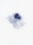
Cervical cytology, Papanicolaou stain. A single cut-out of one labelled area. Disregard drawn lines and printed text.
Neutrophil(s).